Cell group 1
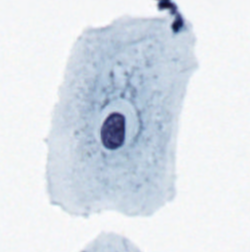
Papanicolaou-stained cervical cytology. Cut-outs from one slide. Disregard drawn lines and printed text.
Intermediate squamous cell(s).
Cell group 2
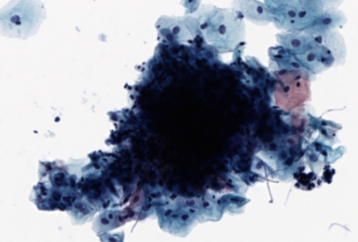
Candida spp.
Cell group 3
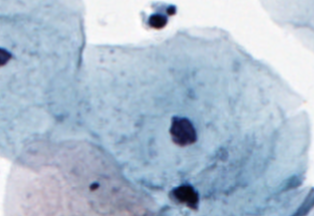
Superficial squamous cell(s). Category: normal cellular component.
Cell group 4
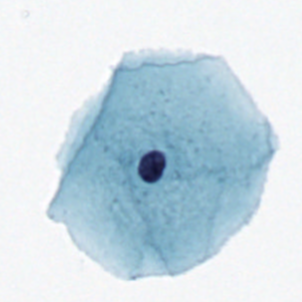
The finding here is superficial squamous cell(s).